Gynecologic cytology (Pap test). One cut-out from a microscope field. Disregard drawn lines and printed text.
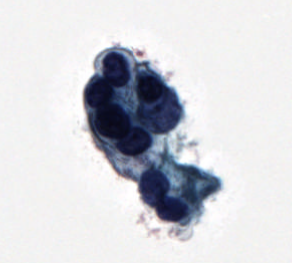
Seen here: atypical glandular cells, not otherwise specified (AGC-NOS) (category: epithelial cell abnormality, glandular).